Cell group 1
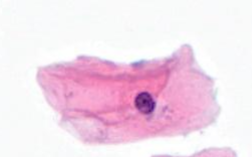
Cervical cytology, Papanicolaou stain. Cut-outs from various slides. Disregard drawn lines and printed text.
Superficial squamous cell(s).
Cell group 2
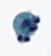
Seen here: parabasal cell(s) (category: normal cellular component).
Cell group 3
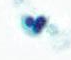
Read as polymorphonuclear neutrophil(s).
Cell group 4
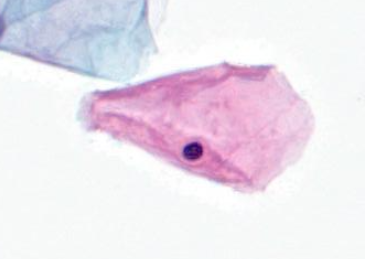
This shows superficial squamous cell(s).